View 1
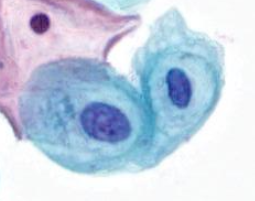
Cervical cytology, Papanicolaou stain.
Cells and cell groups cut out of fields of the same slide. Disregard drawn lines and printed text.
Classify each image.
Squamous metaplasia.
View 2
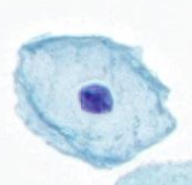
Interpretation: intermediate squamous cell(s).
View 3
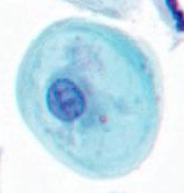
Intermediate squamous cell(s). Category: normal cellular component.
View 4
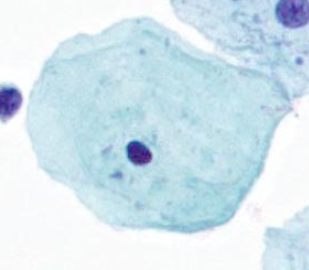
The finding here is superficial squamous cell(s).
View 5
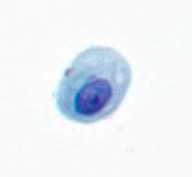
Read as parabasal cell(s).